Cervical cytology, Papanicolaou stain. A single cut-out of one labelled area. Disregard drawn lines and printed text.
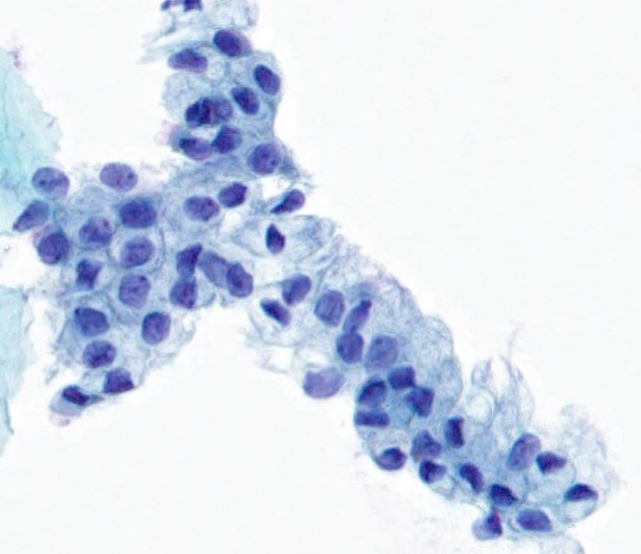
{"finding": "endocervical cell(s)", "category": "normal cellular component"}